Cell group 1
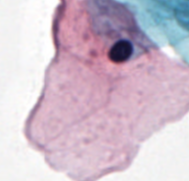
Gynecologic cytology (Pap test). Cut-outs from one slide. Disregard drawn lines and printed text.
Superficial squamous cell(s). Category: normal cellular component.
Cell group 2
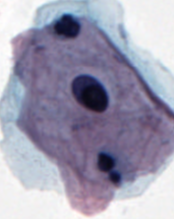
This shows superficial squamous cell(s).
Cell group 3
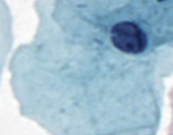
This shows intermediate squamous cell(s).
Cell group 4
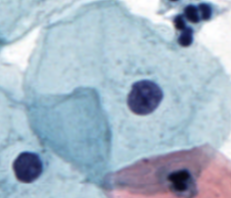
Read as intermediate squamous cell(s).
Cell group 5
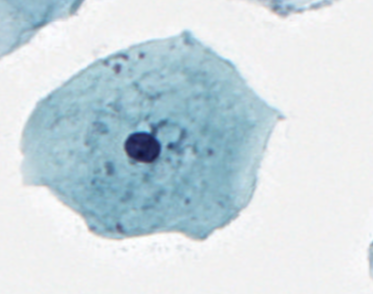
This shows intermediate squamous cell(s).
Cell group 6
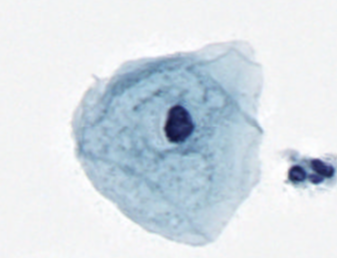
Interpretation: intermediate squamous cell(s).
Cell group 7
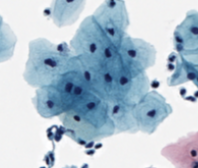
The finding here is intermediate squamous cell(s).
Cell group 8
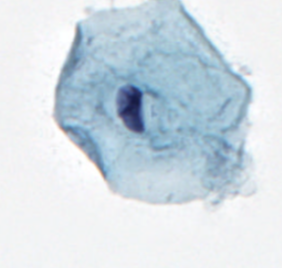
The finding here is intermediate squamous cell(s).